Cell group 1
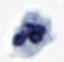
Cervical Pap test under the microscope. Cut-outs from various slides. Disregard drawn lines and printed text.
Interpretation: polymorphonuclear neutrophil(s).
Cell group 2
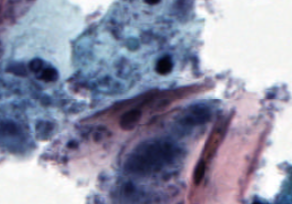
Gardnerella vaginalis (shift in flora suggestive of bacterial vaginosis).
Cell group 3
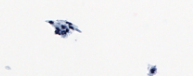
Polymorphonuclear neutrophil(s).
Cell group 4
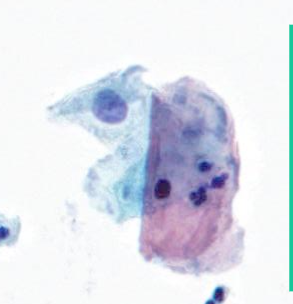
Superficial squamous cell(s). Category: normal cellular component.
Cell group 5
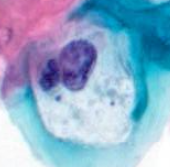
Seen here: low-grade squamous intraepithelial lesion (LSIL) (category: epithelial cell abnormality, squamous).
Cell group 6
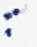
This shows polymorphonuclear neutrophil(s).
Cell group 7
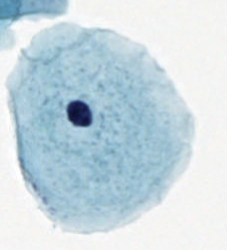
Intermediate squamous cell(s).
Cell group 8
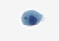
Parabasal cell(s). Category: normal cellular component.